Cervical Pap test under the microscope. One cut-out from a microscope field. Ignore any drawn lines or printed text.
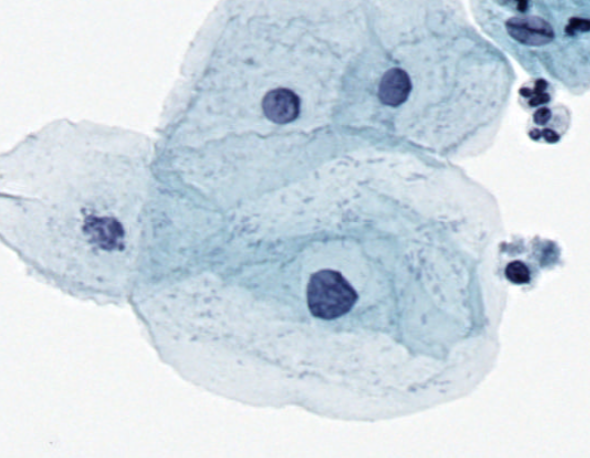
Intermediate squamous cell(s).